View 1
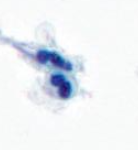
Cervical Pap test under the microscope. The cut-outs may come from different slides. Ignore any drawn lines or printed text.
Interpretation: polymorphonuclear neutrophil(s).
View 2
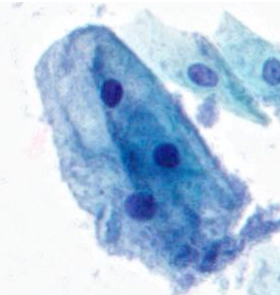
Read as Gardnerella vaginalis.
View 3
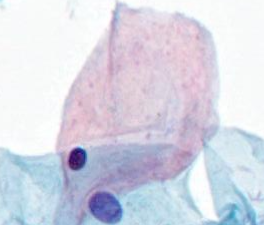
This shows superficial squamous cell(s).
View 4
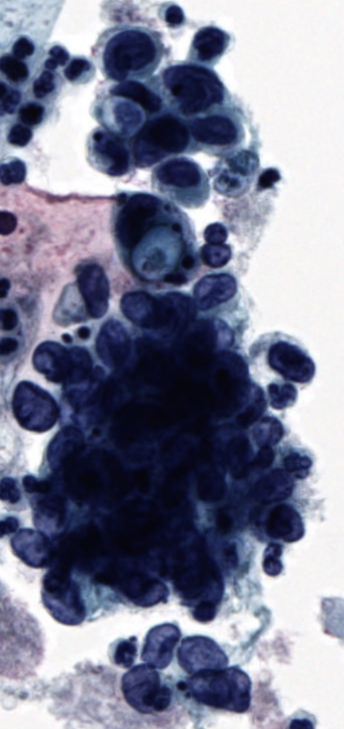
Interpretation: HSIL.
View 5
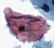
Superficial squamous cell(s). Category: normal cellular component.